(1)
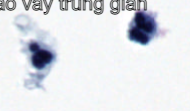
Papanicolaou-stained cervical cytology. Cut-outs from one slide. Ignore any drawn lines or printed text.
This shows neutrophil(s).
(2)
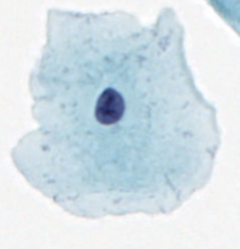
Intermediate squamous cell(s).
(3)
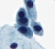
Seen here: squamous metaplasia (category: non-neoplastic finding).
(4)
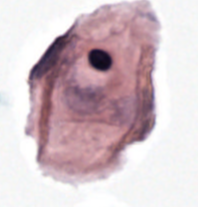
Interpretation: superficial squamous cell(s).
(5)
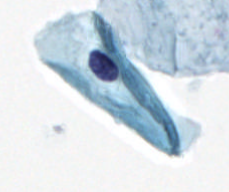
This shows intermediate squamous cell(s).